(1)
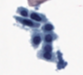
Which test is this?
Papanicolaou-stained cervical cytology.
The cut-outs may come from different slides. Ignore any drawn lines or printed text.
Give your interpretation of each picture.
Seen here: squamous metaplasia (category: non-neoplastic finding).
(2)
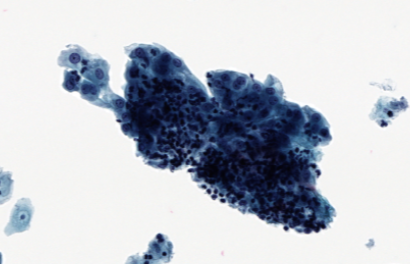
Read as endocervical cells with repair.
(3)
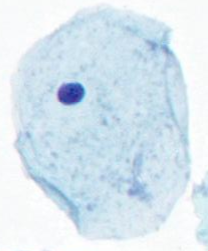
Intermediate squamous cell(s). Category: normal cellular component.